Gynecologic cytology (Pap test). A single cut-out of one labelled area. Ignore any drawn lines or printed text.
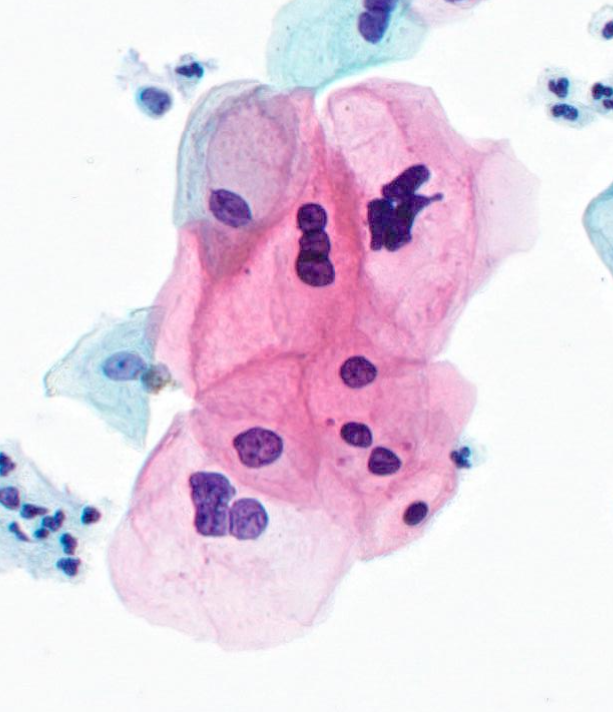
Seen here: ASC-US (category: epithelial cell abnormality, squamous).